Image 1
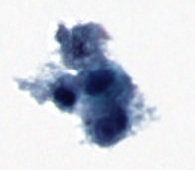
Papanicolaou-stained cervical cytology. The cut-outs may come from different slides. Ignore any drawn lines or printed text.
Read as parabasal cell(s).
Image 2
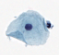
Seen here: intermediate squamous cell(s) (category: normal cellular component).
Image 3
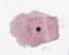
The finding here is superficial squamous cell(s).
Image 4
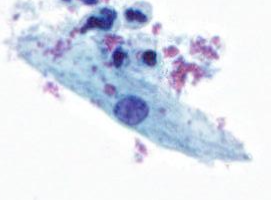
Read as intermediate squamous cell(s).